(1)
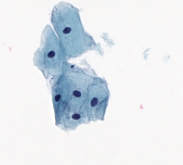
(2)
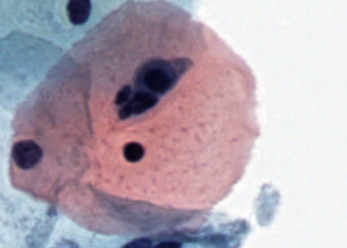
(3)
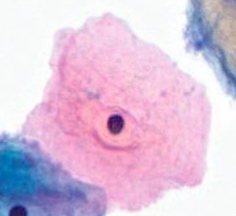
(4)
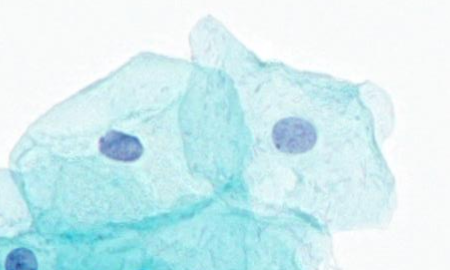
Cervical Pap test under the microscope.
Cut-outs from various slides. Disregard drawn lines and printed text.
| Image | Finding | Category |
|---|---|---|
| 1 | intermediate squamous cell(s) | normal cellular component |
| 2 | superficial squamous cell(s) | normal cellular component |
| 3 | superficial squamous cell(s) | normal cellular component |
| 4 | intermediate squamous cell(s) | normal cellular component |